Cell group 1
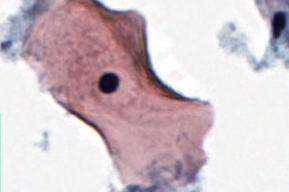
Papanicolaou-stained cervical cytology.
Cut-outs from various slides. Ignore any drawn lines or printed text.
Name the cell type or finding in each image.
Read as superficial squamous cell(s).
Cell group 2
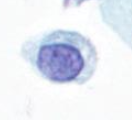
Read as HSIL.
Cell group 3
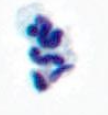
Read as polymorphonuclear neutrophil(s).
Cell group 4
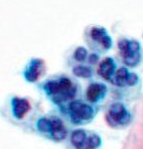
Interpretation: polymorphonuclear neutrophil(s).